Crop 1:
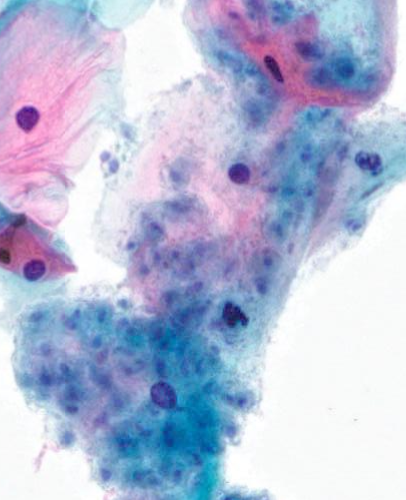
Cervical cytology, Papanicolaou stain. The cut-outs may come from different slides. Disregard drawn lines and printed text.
Interpretation: Trichomonas vaginalis.
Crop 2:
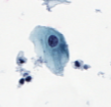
Seen here: intermediate squamous cell(s) (category: normal cellular component).
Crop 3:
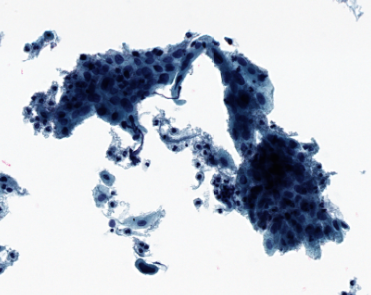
This shows parabasal cell(s).